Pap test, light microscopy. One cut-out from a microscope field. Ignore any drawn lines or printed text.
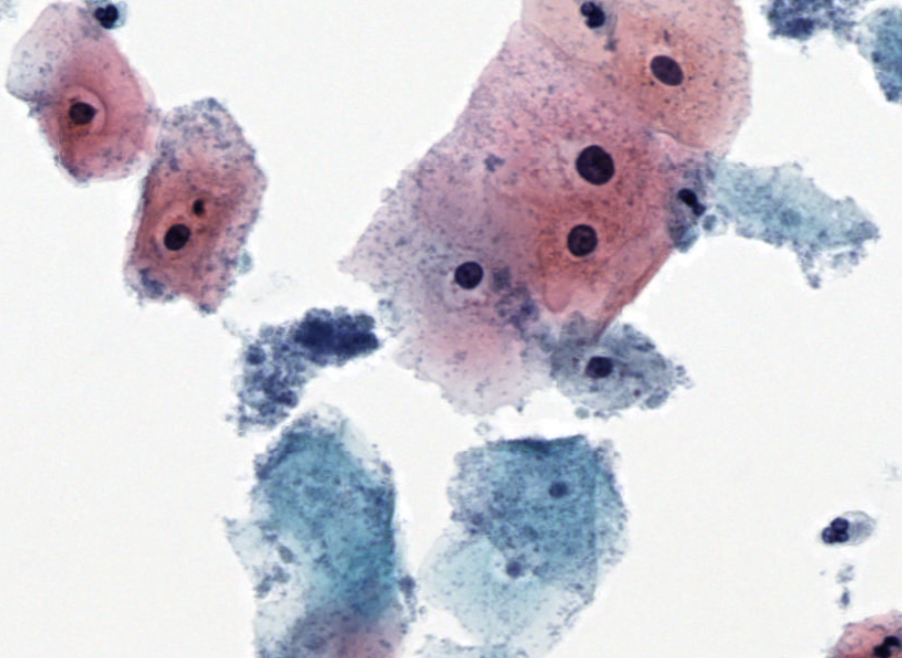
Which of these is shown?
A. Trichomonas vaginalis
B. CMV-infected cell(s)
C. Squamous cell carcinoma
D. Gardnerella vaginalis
D. Gardnerella vaginalis